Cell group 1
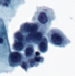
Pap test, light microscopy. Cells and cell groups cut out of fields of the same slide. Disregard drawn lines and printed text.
The finding here is high-grade squamous intraepithelial lesion (HSIL).
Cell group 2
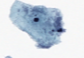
Read as shift in flora suggestive of bacterial vaginosis.
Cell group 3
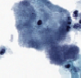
Shift in flora suggestive of bacterial vaginosis.
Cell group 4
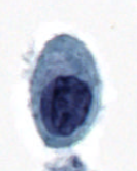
Interpretation: high-grade squamous intraepithelial lesion (HSIL).
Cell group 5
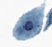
Read as parabasal cell(s).
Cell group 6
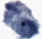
Shift in flora suggestive of bacterial vaginosis. Category: organism.
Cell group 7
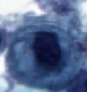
Interpretation: parabasal cell(s).
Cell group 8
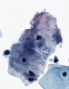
Read as shift in flora suggestive of bacterial vaginosis.